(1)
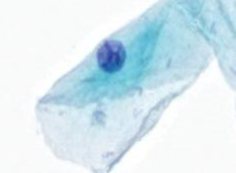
Gynecologic cytology (Pap test).
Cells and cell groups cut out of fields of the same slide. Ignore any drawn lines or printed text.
Finding: intermediate squamous cell(s)
Category: normal cellular component
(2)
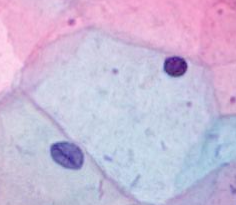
Finding: superficial squamous cell(s)
Category: normal cellular component